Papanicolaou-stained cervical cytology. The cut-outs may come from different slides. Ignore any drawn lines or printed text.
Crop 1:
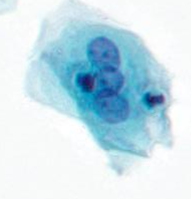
Finding: intermediate squamous cell(s)
Category: normal cellular component
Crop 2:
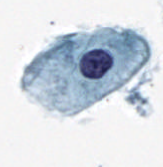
Finding: intermediate squamous cell(s)
Category: normal cellular component